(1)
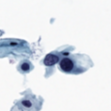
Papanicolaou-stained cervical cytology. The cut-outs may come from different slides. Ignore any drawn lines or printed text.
Read as atypical squamous cells, cannot exclude HSIL (ASC-H).
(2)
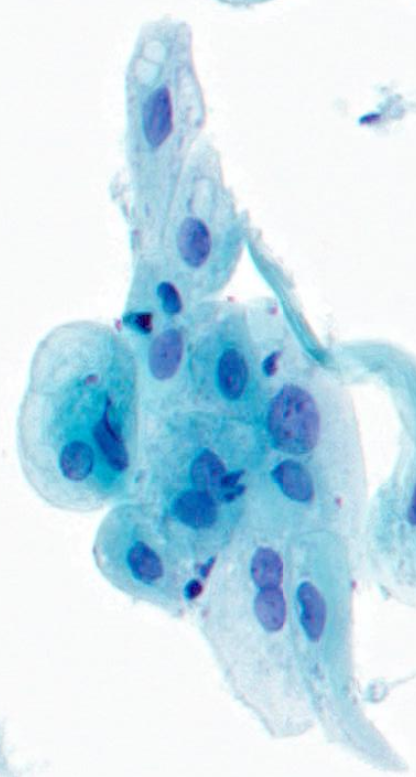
Read as ASC-US.
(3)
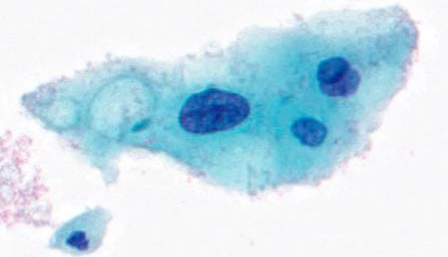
Read as LSIL.